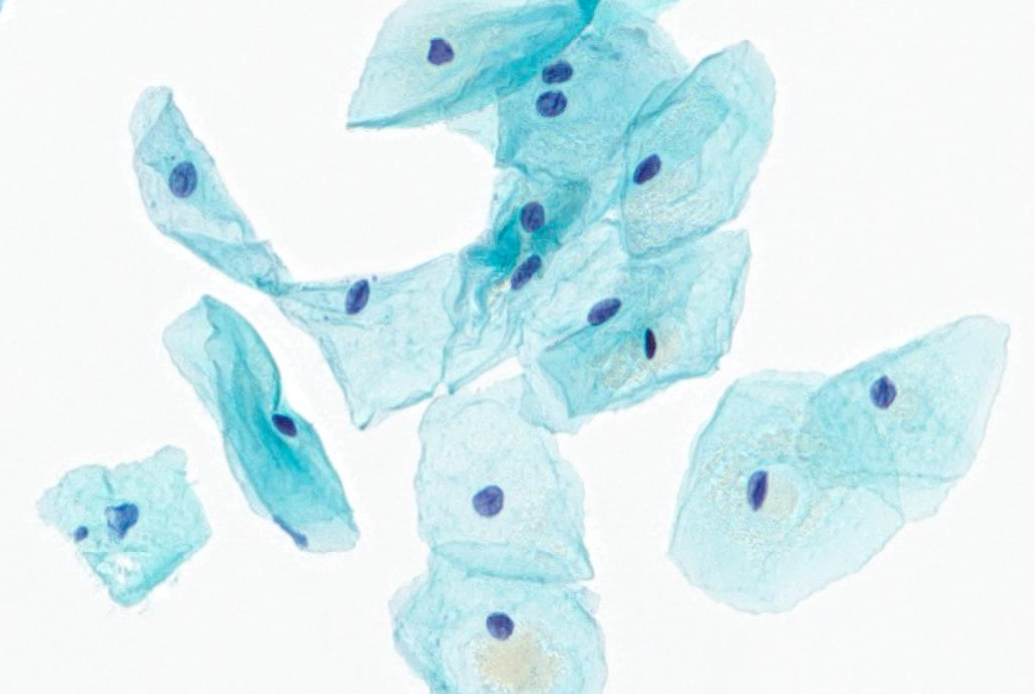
Pap test, light microscopy.
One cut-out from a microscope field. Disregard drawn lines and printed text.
This shows intermediate squamous cell(s).